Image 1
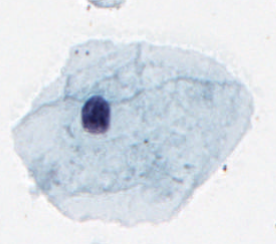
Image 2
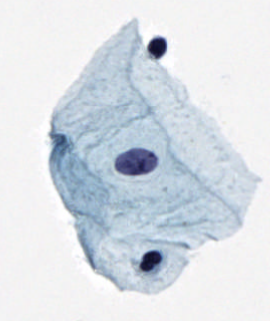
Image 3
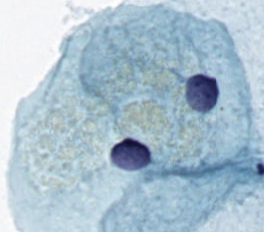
Papanicolaou-stained cervical cytology.
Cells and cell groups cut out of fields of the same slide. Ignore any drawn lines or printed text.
{"image_1": "intermediate squamous cell(s)", "image_2": "intermediate squamous cell(s)", "image_3": "intermediate squamous cell(s)"}